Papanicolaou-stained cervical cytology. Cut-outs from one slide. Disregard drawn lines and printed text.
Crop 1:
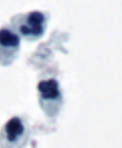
This shows polymorphonuclear neutrophil(s).
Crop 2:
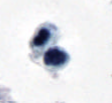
The finding here is polymorphonuclear neutrophil(s).
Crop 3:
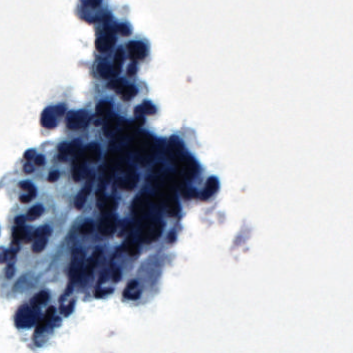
The finding here is polymorphonuclear neutrophil(s).
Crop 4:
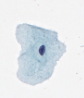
Intermediate squamous cell(s). Category: normal cellular component.
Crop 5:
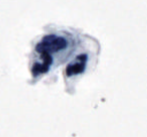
This shows polymorphonuclear neutrophil(s).
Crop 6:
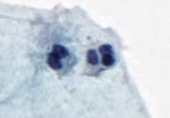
This shows polymorphonuclear neutrophil(s).
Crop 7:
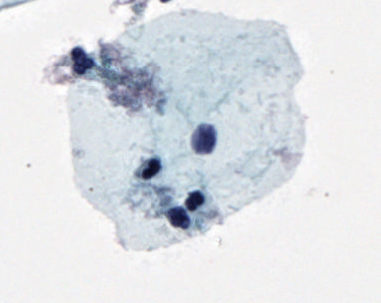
Intermediate squamous cell(s). Category: normal cellular component.